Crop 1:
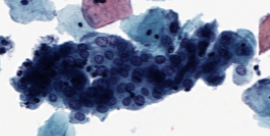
Gynecologic cytology (Pap test).
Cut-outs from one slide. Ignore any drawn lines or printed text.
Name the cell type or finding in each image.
This shows endocervical cell(s).
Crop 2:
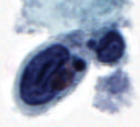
High-grade squamous intraepithelial lesion (HSIL). Category: epithelial cell abnormality, squamous.
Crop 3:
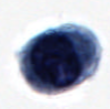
This shows atypical squamous cells, cannot exclude HSIL (ASC-H).
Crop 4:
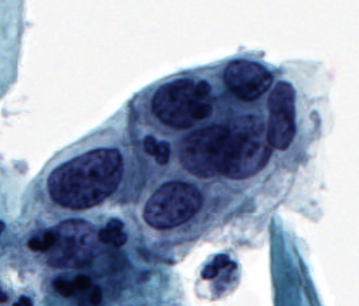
Read as high-grade squamous intraepithelial lesion (HSIL).